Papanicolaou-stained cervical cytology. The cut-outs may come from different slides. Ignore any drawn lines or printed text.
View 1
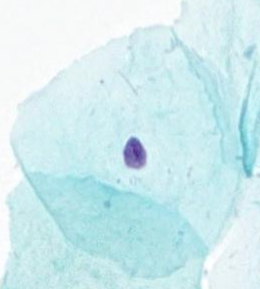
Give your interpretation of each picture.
Seen here: intermediate squamous cell(s) (category: normal cellular component).
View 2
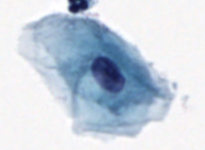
This shows intermediate squamous cell(s).
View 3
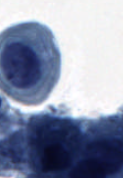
Read as parabasal cell(s).
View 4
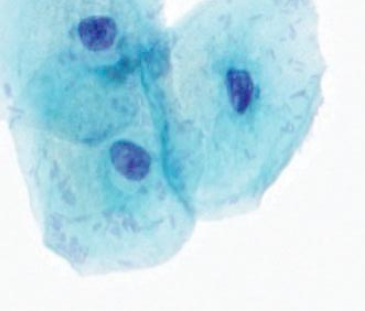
Interpretation: intermediate squamous cell(s).
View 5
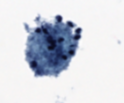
Shift in flora suggestive of bacterial vaginosis.